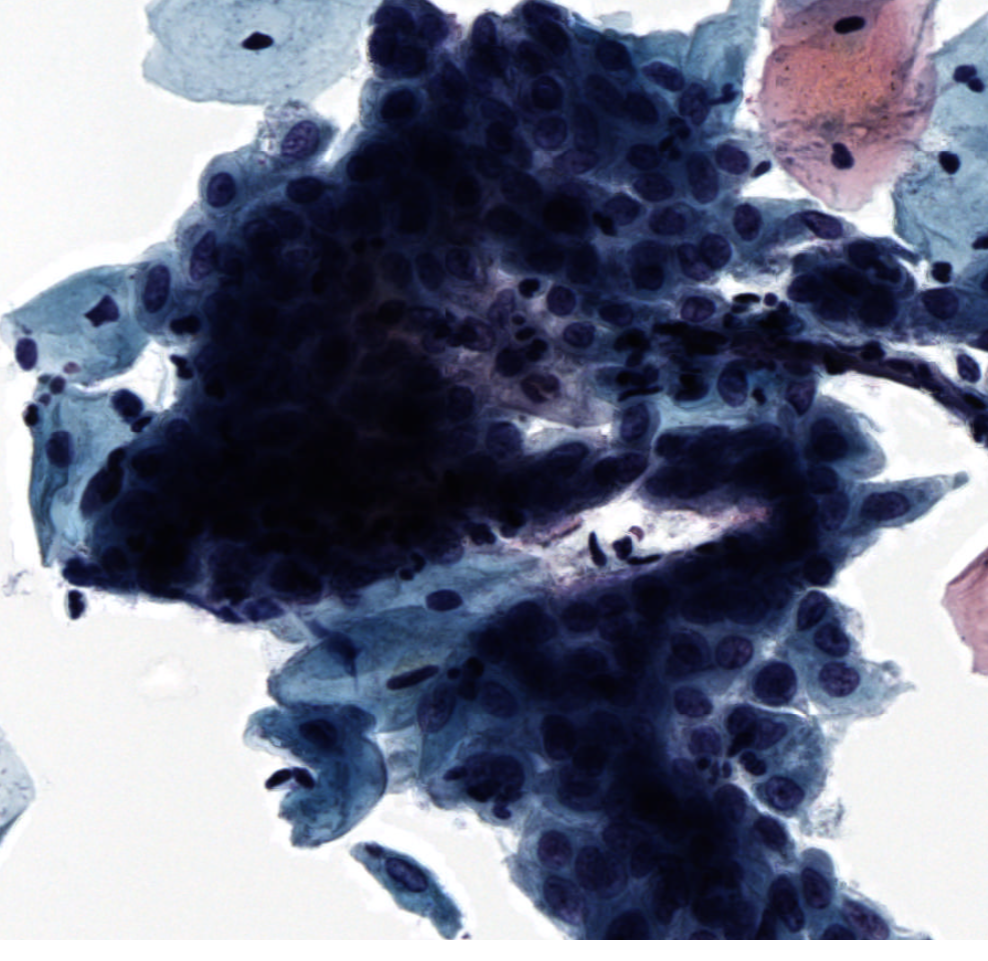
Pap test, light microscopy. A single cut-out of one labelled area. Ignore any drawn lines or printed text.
This shows endocervical glandular cell(s).